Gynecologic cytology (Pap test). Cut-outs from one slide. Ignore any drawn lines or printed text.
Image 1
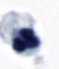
Interpretation: neutrophil(s).
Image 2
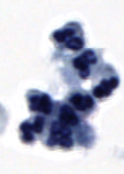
Neutrophil(s).
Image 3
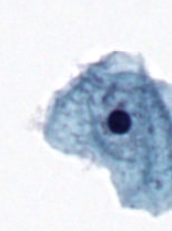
Read as superficial squamous cell(s).
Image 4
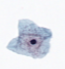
Seen here: superficial squamous cell(s) (category: normal cellular component).